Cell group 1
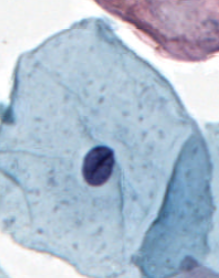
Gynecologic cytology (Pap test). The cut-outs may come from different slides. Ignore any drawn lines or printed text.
Interpretation: intermediate squamous cell(s).
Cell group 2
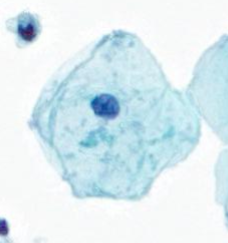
This shows intermediate squamous cell(s).
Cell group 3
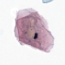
Seen here: superficial squamous cell(s) (category: normal cellular component).
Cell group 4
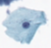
The finding here is intermediate squamous cell(s).